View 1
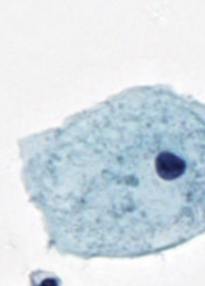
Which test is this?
Cervical Pap test under the microscope.
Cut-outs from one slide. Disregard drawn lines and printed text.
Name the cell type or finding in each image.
Intermediate squamous cell(s).
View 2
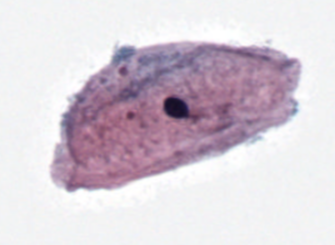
This shows superficial squamous cell(s).
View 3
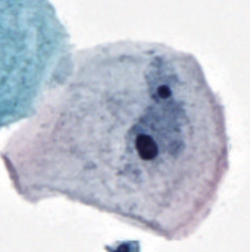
Interpretation: superficial squamous cell(s).
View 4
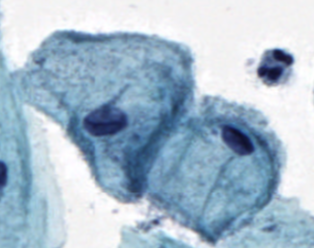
Intermediate squamous cell(s). Category: normal cellular component.